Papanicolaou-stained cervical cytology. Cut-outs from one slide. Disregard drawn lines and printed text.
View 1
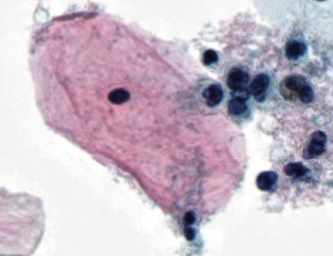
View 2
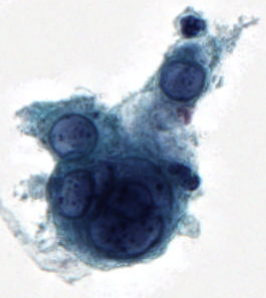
View 1: superficial squamous cell(s)
View 2: HSV-infected cell(s)